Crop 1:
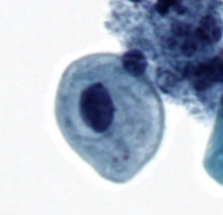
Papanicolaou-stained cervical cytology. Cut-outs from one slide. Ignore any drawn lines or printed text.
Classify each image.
Intermediate squamous cell(s).
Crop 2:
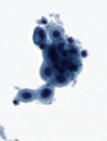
Squamous metaplasia.
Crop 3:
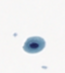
Squamous metaplasia. Category: non-neoplastic finding.
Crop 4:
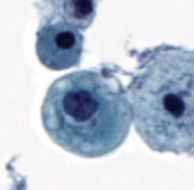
Interpretation: squamous metaplasia.
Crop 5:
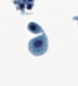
Interpretation: squamous metaplasia.